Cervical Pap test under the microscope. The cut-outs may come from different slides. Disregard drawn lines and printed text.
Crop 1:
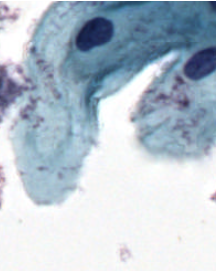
Finding: intermediate squamous cell(s)
Category: normal cellular component
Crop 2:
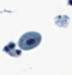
Finding: squamous metaplasia
Category: non-neoplastic finding
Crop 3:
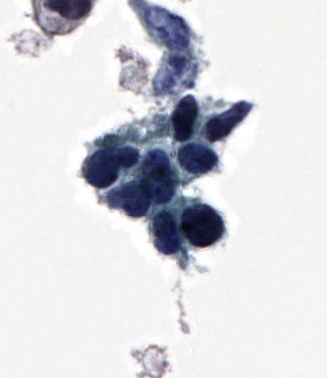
Finding: high-grade squamous intraepithelial lesion (HSIL)
Category: epithelial cell abnormality, squamous
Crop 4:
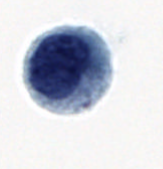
Finding: parabasal cell(s)
Category: normal cellular component
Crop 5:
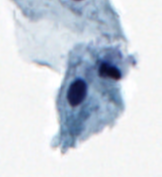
Finding: superficial squamous cell(s)
Category: normal cellular component